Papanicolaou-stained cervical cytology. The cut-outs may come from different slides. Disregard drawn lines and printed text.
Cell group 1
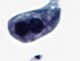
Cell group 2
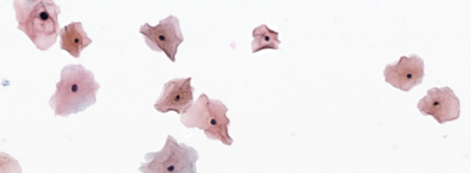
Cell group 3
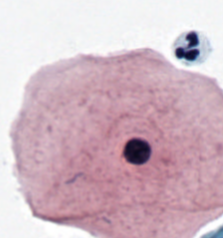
Cell group 1: LSIL
Cell group 2: superficial squamous cell(s)
Cell group 3: superficial squamous cell(s)